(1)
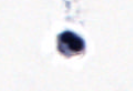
Cervical Pap test under the microscope.
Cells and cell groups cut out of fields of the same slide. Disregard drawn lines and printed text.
Polymorphonuclear neutrophil(s).
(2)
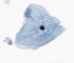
The finding here is superficial squamous cell(s).
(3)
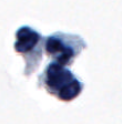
This shows polymorphonuclear neutrophil(s).